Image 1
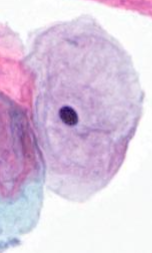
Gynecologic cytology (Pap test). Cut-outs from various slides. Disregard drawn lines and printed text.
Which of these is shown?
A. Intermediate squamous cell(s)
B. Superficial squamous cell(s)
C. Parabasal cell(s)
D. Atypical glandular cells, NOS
B. Superficial squamous cell(s)
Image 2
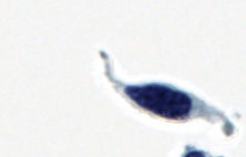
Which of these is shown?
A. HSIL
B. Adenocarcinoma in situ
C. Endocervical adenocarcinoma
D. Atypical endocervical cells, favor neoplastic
A. HSIL
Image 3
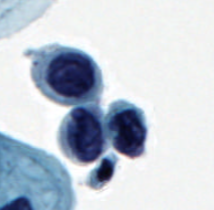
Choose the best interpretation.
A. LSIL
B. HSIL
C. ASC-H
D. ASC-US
C. ASC-H